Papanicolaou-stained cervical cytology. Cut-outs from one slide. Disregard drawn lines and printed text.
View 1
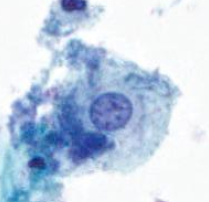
Finding: ASC-US
Category: epithelial cell abnormality, squamous
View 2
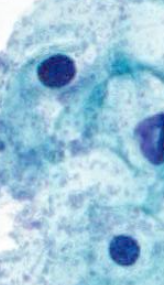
Finding: ASC-US
Category: epithelial cell abnormality, squamous
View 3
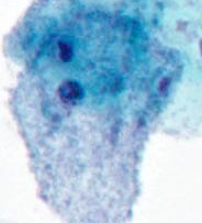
Finding: Gardnerella vaginalis
Category: organism
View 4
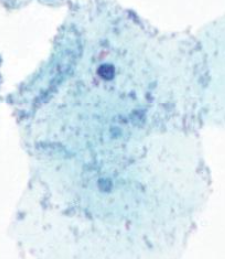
Finding: Gardnerella vaginalis
Category: organism
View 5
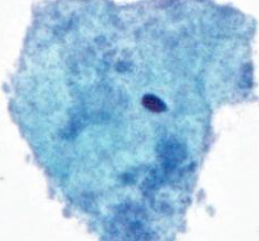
Finding: Gardnerella vaginalis
Category: organism
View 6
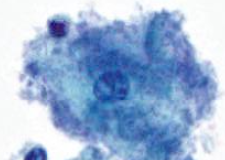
Finding: ASC-US
Category: epithelial cell abnormality, squamous
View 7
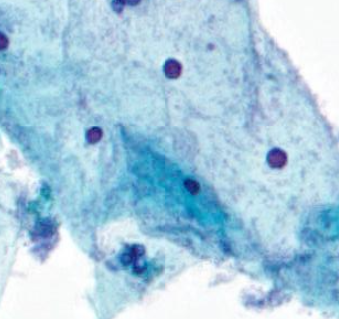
Finding: Gardnerella vaginalis
Category: organism
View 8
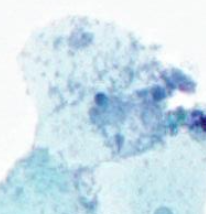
Finding: Gardnerella vaginalis
Category: organism